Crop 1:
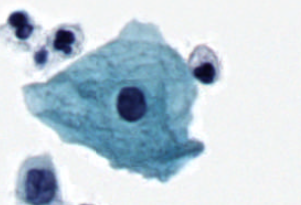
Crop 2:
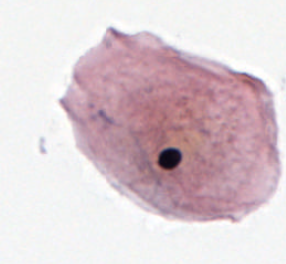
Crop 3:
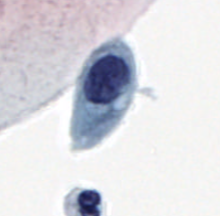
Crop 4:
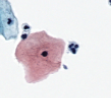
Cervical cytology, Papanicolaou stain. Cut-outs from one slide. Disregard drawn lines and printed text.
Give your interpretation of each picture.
Crop 1: intermediate squamous cell(s)
Crop 2: superficial squamous cell(s)
Crop 3: atypical squamous cells, cannot exclude HSIL (ASC-H)
Crop 4: superficial squamous cell(s)